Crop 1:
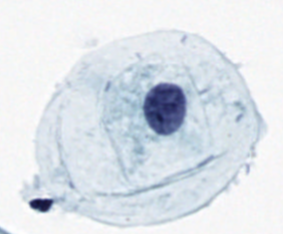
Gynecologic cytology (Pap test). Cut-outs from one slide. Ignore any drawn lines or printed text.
The finding here is intermediate squamous cell(s).
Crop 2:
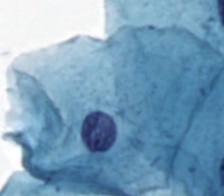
The finding here is intermediate squamous cell(s).
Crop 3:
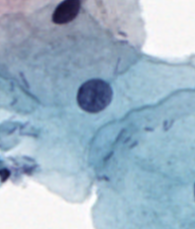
The finding here is intermediate squamous cell(s).